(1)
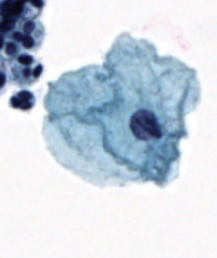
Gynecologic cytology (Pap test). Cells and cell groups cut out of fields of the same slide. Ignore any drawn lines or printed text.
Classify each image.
Seen here: intermediate squamous cell(s) (category: normal cellular component).
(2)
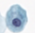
The finding here is squamous metaplasia.
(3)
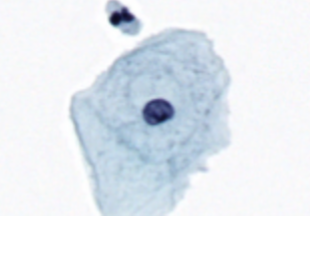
Intermediate squamous cell(s).